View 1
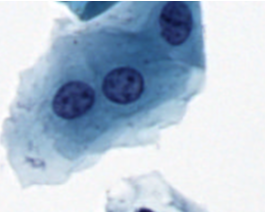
Papanicolaou-stained cervical cytology.
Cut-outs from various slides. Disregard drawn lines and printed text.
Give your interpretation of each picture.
Interpretation: intermediate squamous cell(s).
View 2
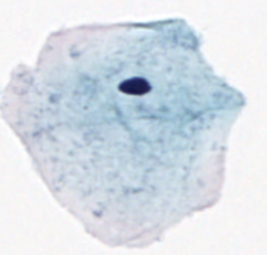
Superficial squamous cell(s).
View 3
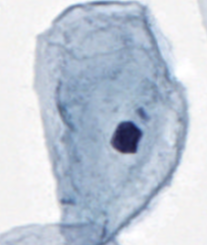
Interpretation: superficial squamous cell(s).
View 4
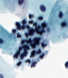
Polymorphonuclear neutrophil(s).